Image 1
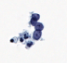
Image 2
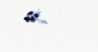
Pap test, light microscopy.
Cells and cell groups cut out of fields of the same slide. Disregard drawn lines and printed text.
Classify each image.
Image 1: HSIL
Image 2: polymorphonuclear neutrophil(s)